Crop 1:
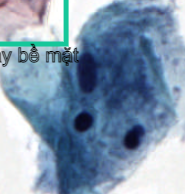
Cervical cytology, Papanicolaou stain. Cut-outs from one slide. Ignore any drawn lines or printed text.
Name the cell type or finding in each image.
Seen here: superficial squamous cell(s) (category: normal cellular component).
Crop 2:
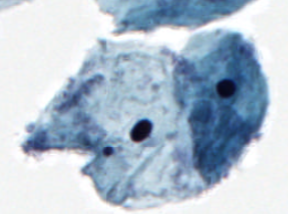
Seen here: Gardnerella vaginalis (category: organism).
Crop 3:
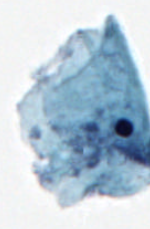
This shows superficial squamous cell(s).
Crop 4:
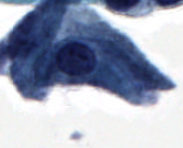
Read as intermediate squamous cell(s).
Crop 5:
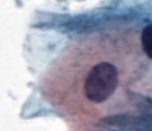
This shows intermediate squamous cell(s).
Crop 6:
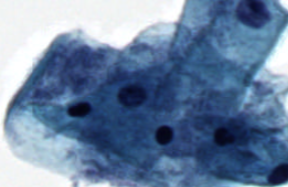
This shows intermediate squamous cell(s).
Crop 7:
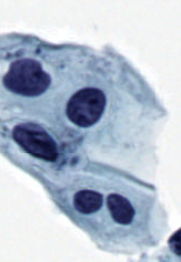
This shows atypical squamous cells of undetermined significance (ASC-US).
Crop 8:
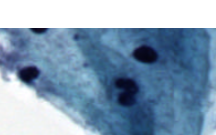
Read as superficial squamous cell(s).